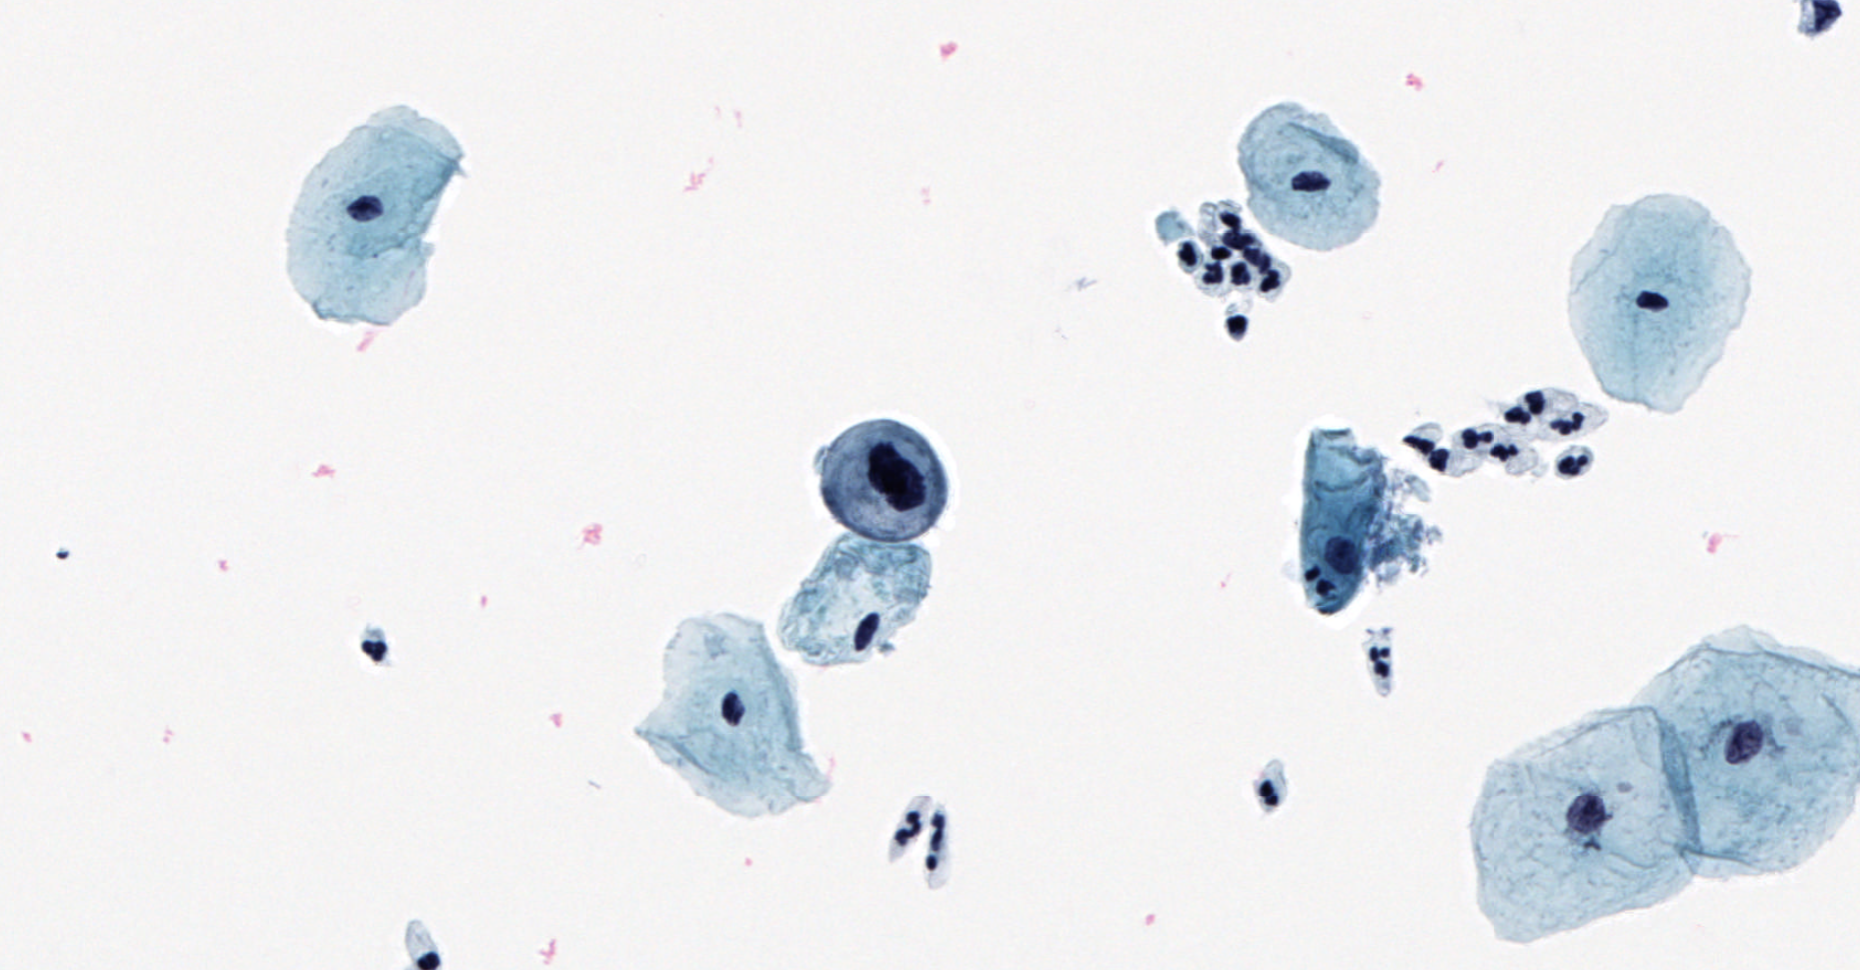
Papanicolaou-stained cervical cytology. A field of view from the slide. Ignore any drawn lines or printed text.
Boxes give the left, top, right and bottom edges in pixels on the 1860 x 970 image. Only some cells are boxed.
- left=186, top=53, right=557, bottom=390: intermediate squamous cell(s)
- left=736, top=392, right=992, bottom=613: HSIL
- left=1211, top=386, right=1545, bottom=650: intermediate squamous cell(s)
- left=1495, top=639, right=1860, bottom=970: intermediate squamous cell(s)